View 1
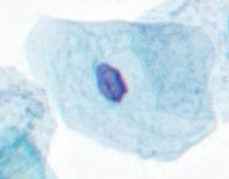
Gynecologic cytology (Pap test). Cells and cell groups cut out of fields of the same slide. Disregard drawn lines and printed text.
Read as intermediate squamous cell(s).
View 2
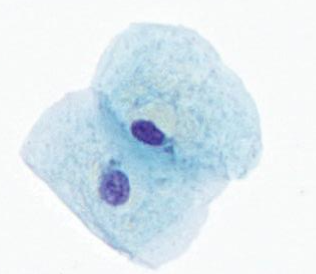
The finding here is intermediate squamous cell(s).
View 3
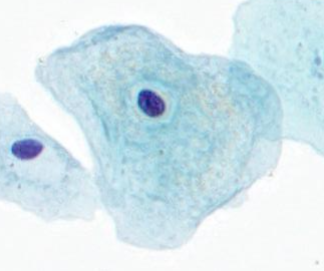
This shows superficial squamous cell(s).
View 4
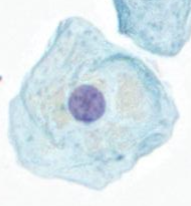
Read as intermediate squamous cell(s).
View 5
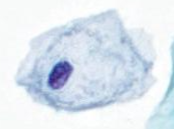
Intermediate squamous cell(s).
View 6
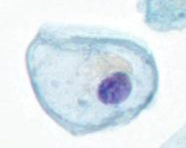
Read as intermediate squamous cell(s).